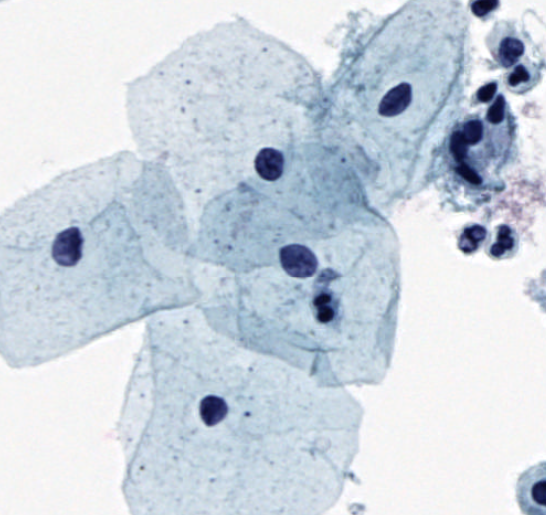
Papanicolaou-stained cervical cytology.
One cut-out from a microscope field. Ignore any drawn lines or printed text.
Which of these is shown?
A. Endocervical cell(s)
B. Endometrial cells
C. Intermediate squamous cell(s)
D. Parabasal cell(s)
C. Intermediate squamous cell(s)